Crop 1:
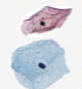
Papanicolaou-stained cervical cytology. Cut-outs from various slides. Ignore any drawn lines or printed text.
Seen here: superficial squamous cell(s) (category: normal cellular component).
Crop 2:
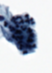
The finding here is neutrophil(s).
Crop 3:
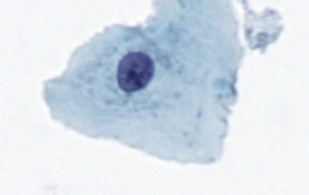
The finding here is intermediate squamous cell(s).
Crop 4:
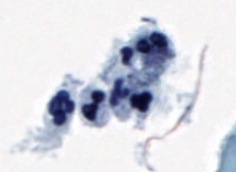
This shows neutrophil(s).
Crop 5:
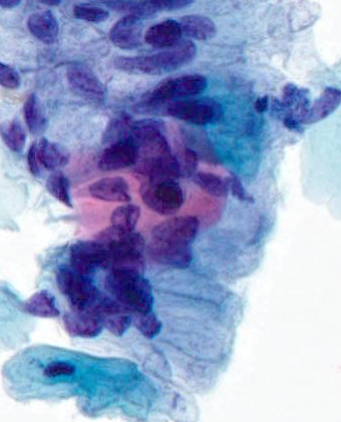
The finding here is endocervical cell(s).
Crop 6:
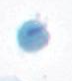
Read as Trichomonas vaginalis.
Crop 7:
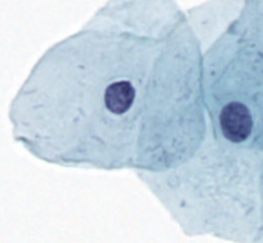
Read as intermediate squamous cell(s).
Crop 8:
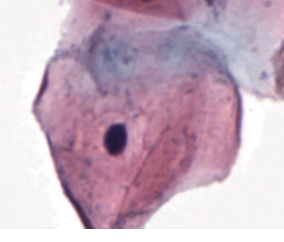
This shows superficial squamous cell(s).